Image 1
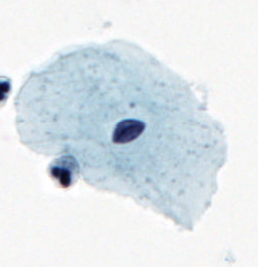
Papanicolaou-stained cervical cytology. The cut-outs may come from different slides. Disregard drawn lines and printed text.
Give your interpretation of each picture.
The finding here is intermediate squamous cell(s).
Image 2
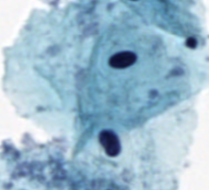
The finding here is superficial squamous cell(s).
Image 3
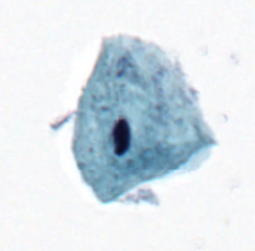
This shows intermediate squamous cell(s).
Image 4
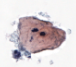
Superficial squamous cell(s).
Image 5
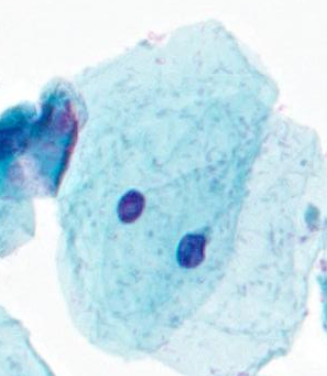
Superficial squamous cell(s).